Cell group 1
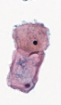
Papanicolaou-stained cervical cytology.
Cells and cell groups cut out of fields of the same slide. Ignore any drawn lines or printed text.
Superficial squamous cell(s).
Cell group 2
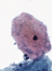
Seen here: superficial squamous cell(s) (category: normal cellular component).